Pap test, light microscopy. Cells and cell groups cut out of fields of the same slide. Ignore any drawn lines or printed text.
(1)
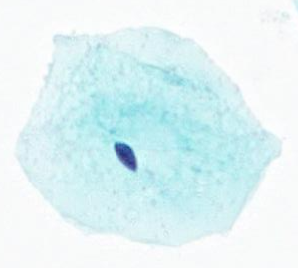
Superficial squamous cell(s).
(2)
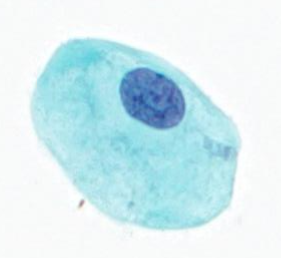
ASC-US. Category: epithelial cell abnormality, squamous.
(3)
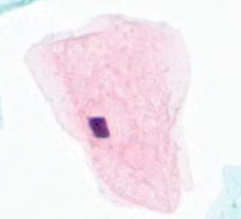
Interpretation: superficial squamous cell(s).
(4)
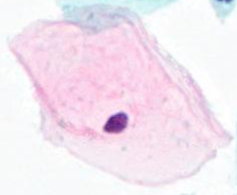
Superficial squamous cell(s).
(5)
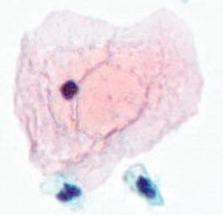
Seen here: superficial squamous cell(s) (category: normal cellular component).
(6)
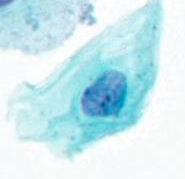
Interpretation: squamous cell(s) with repair.